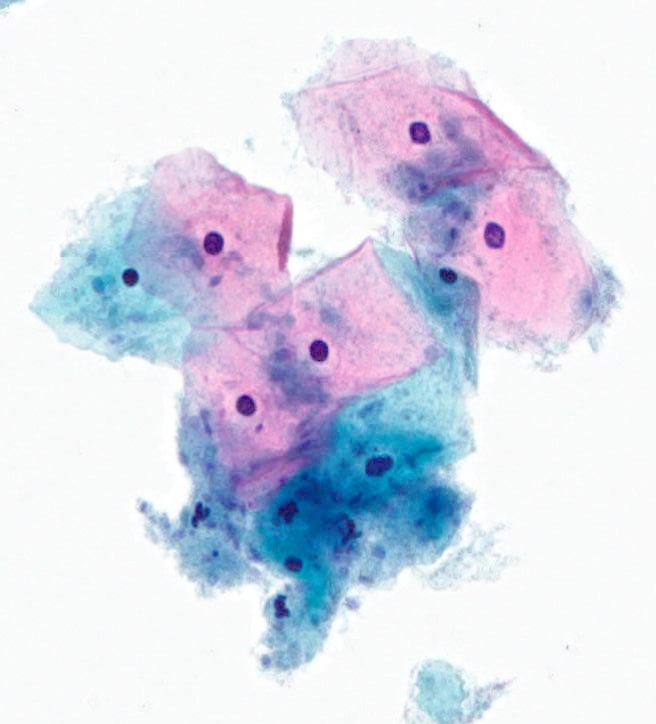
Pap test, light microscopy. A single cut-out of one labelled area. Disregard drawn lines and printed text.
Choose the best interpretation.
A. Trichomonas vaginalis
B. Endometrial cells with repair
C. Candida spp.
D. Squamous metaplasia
A. Trichomonas vaginalis